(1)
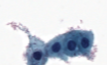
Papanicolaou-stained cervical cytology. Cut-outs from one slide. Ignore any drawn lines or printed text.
Read as squamous metaplasia.
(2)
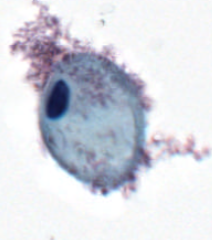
Parabasal cell(s).
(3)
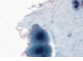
Seen here: basal cell(s) (category: normal cellular component).
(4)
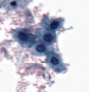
Interpretation: squamous metaplasia.
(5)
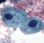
Squamous metaplasia.